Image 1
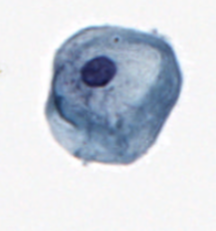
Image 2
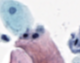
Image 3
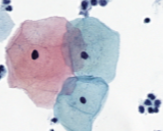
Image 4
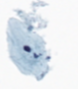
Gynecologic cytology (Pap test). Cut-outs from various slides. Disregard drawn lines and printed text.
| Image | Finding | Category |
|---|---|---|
| 1 | ASC-US | epithelial cell abnormality, squamous |
| 2 | Trichomonas vaginalis | organism |
| 3 | intermediate squamous cell(s) | normal cellular component |
| 4 | superficial squamous cell(s) | normal cellular component |